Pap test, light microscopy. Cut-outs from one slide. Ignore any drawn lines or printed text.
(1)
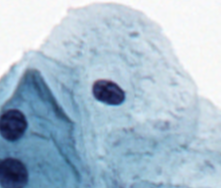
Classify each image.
This shows intermediate squamous cell(s).
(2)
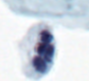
The finding here is neutrophil(s).
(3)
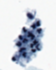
Neutrophil(s).
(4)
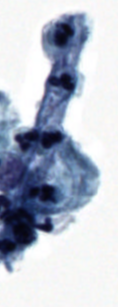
This shows neutrophil(s).
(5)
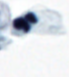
The finding here is neutrophil(s).
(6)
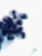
This shows neutrophil(s).